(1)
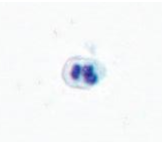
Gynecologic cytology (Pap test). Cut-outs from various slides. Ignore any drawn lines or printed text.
Read as neutrophil(s).
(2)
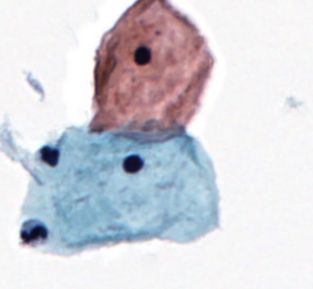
Interpretation: superficial squamous cell(s).
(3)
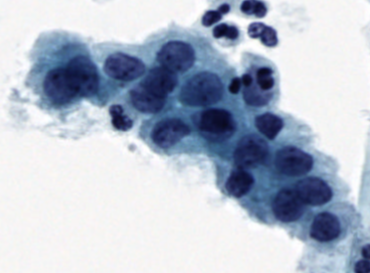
Endocervical glandular cell(s).
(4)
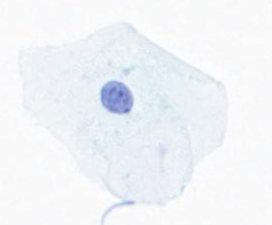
This shows intermediate squamous cell(s).